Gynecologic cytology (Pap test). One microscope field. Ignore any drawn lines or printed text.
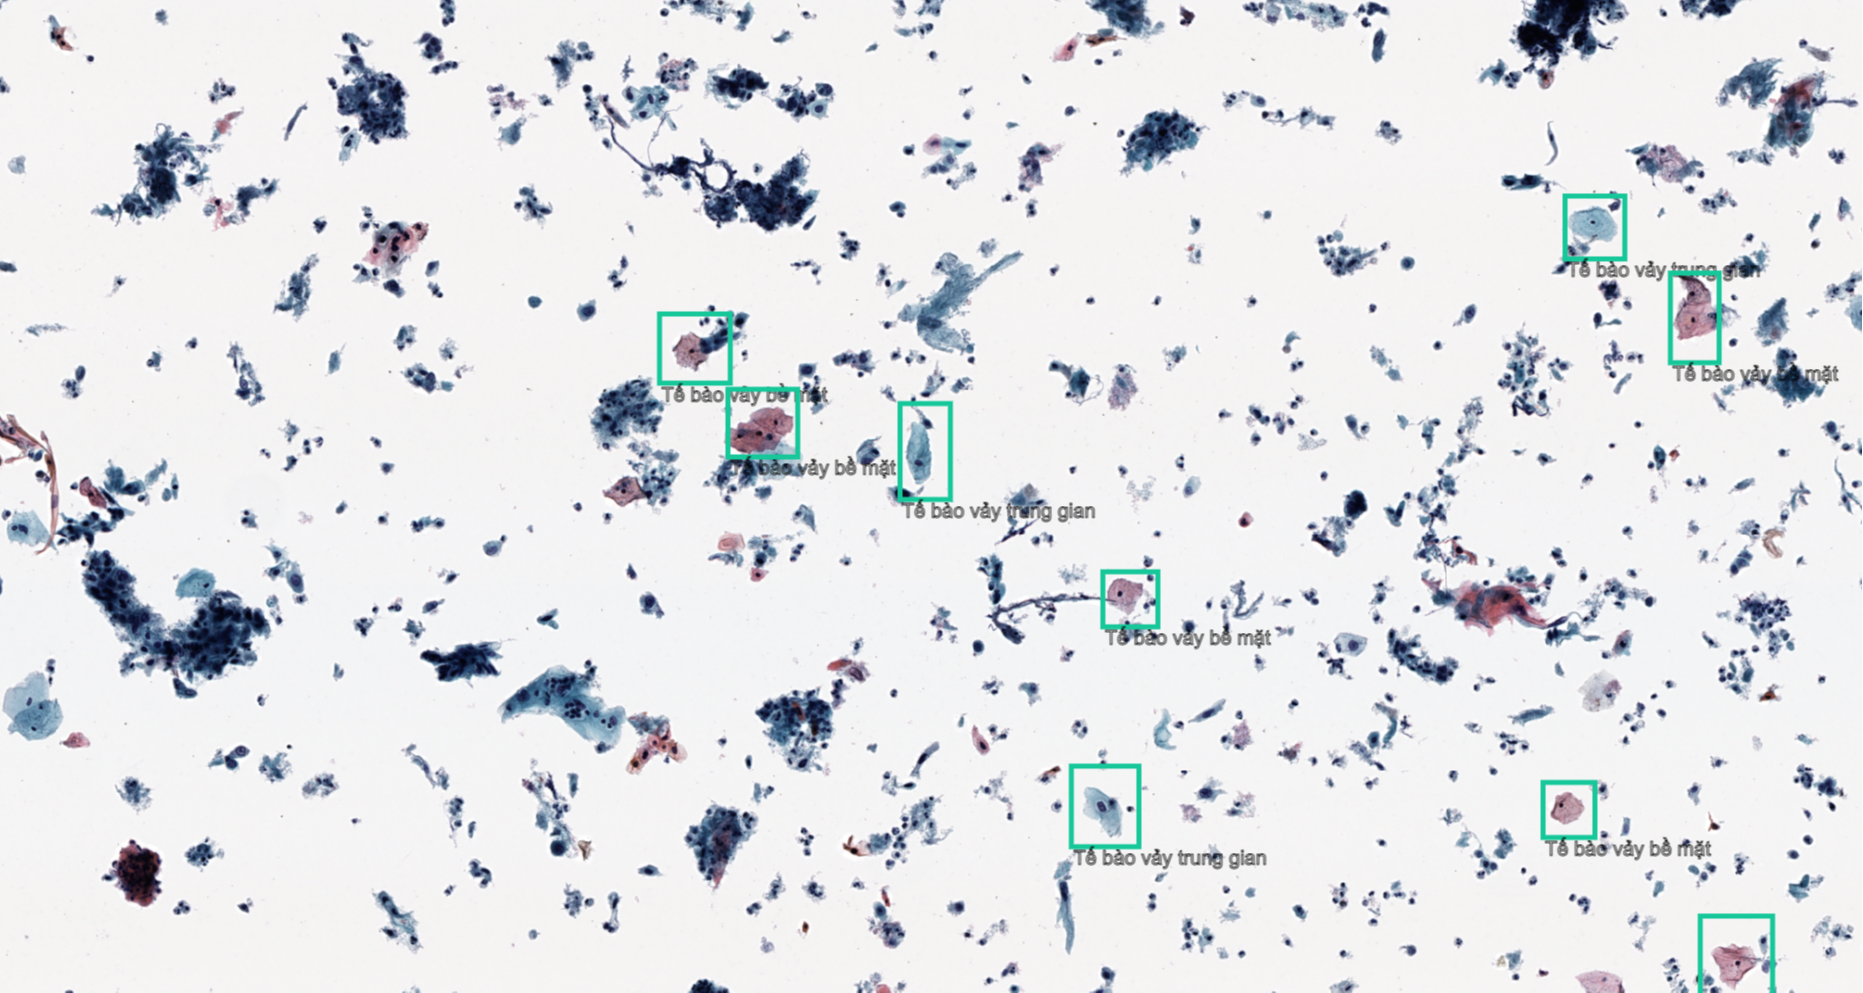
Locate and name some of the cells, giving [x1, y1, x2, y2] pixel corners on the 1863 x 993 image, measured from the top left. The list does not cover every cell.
- [1, 671, 70, 747]: superficial squamous cell(s)
- [660, 314, 731, 384]: superficial squamous cell(s)
- [728, 390, 798, 457]: superficial squamous cell(s)
- [901, 404, 951, 500]: intermediate squamous cell(s)
- [1072, 767, 1139, 847]: intermediate squamous cell(s)
- [1103, 572, 1158, 627]: superficial squamous cell(s)
- [1544, 783, 1595, 838]: superficial squamous cell(s)
- [1671, 274, 1720, 363]: superficial squamous cell(s)
- [1701, 917, 1773, 993]: superficial squamous cell(s)